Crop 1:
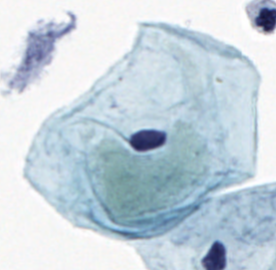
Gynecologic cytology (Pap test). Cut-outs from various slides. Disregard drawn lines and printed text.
{"finding": "intermediate squamous cell(s)", "category": "normal cellular component"}
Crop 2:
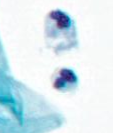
{"finding": "neutrophil(s)"}
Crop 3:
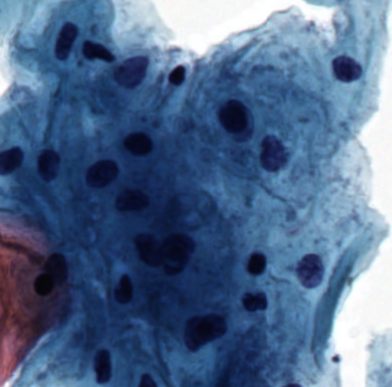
{"finding": "intermediate squamous cell(s)", "category": "normal cellular component"}
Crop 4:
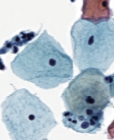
{"finding": "intermediate squamous cell(s)", "category": "normal cellular component"}
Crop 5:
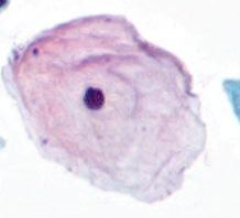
{"finding": "superficial squamous cell(s)", "category": "normal cellular component"}